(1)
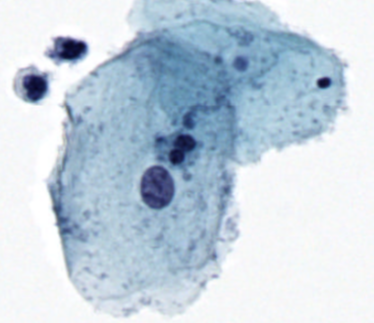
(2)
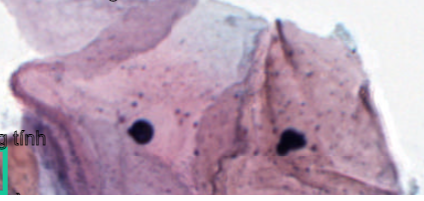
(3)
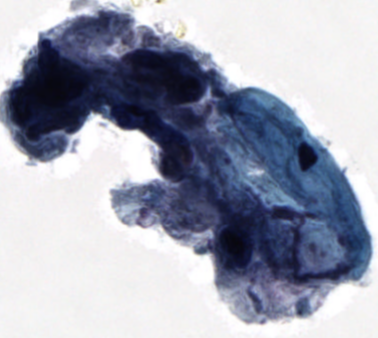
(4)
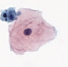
Pap test, light microscopy.
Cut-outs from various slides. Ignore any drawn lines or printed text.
{"image_1": "intermediate squamous cell(s)", "image_2": "superficial squamous cell(s)", "image_3": "LSIL", "image_4": "superficial squamous cell(s)"}